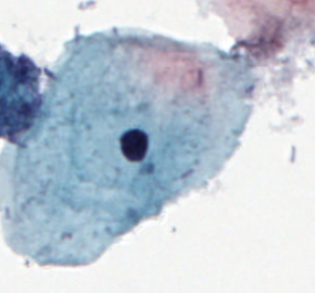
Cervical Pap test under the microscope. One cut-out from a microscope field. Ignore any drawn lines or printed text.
The finding here is superficial squamous cell(s).